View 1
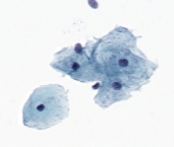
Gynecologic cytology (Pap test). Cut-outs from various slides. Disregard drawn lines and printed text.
Finding: intermediate squamous cell(s)
Category: normal cellular component
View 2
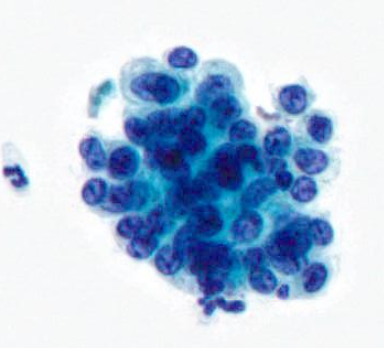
Finding: atypical endocervical cells, favor neoplastic
Category: epithelial cell abnormality, glandular
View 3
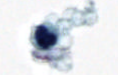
Finding: polymorphonuclear neutrophil(s)
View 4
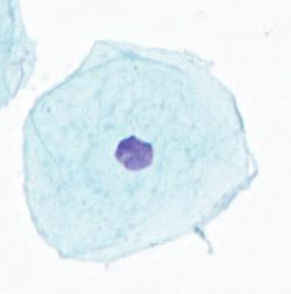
Finding: intermediate squamous cell(s)
Category: normal cellular component
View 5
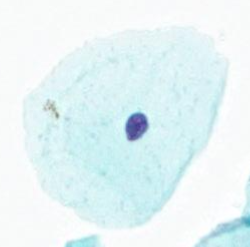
Finding: superficial squamous cell(s)
Category: normal cellular component
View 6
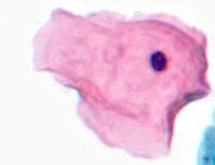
Finding: superficial squamous cell(s)
Category: normal cellular component
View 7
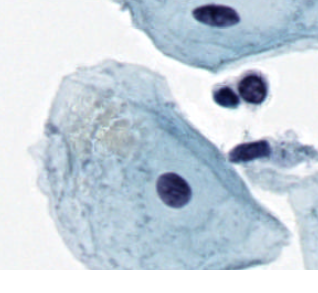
Finding: intermediate squamous cell(s)
Category: normal cellular component
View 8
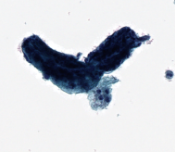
Finding: HSIL
Category: epithelial cell abnormality, squamous